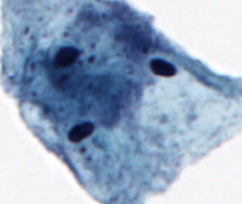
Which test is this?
Papanicolaou-stained cervical cytology.
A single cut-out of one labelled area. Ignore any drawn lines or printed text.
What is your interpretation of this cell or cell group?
The finding here is Gardnerella vaginalis (shift in flora suggestive of bacterial vaginosis).